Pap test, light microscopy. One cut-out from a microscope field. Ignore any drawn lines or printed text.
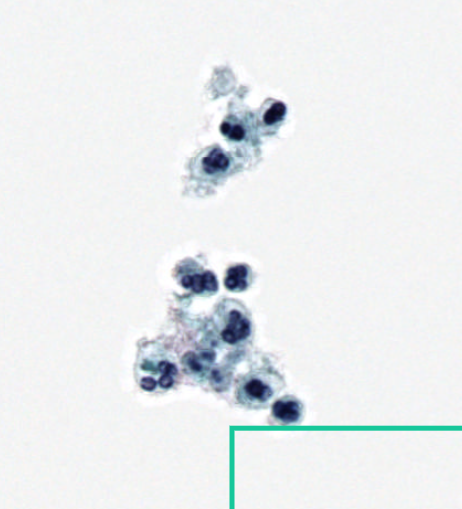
Finding: polymorphonuclear neutrophil(s)